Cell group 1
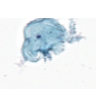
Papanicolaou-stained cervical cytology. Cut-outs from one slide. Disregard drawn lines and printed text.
Finding: Gardnerella vaginalis (shift in flora suggestive of bacterial vaginosis)
Category: organism
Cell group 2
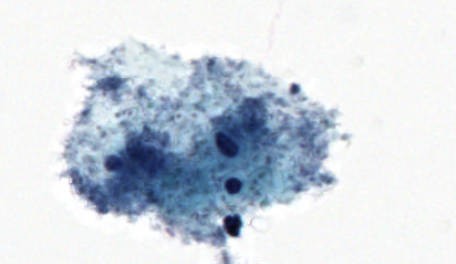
Finding: Gardnerella vaginalis (shift in flora suggestive of bacterial vaginosis)
Category: organism
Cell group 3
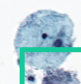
Finding: Gardnerella vaginalis (shift in flora suggestive of bacterial vaginosis)
Category: organism
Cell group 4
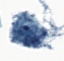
Finding: Gardnerella vaginalis (shift in flora suggestive of bacterial vaginosis)
Category: organism
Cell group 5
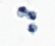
Finding: polymorphonuclear neutrophil(s)